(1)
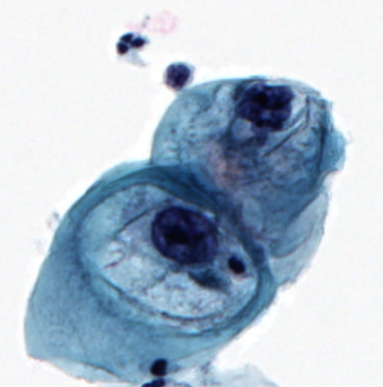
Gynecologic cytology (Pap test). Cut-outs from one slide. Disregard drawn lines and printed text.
Finding: LSIL
Category: epithelial cell abnormality, squamous
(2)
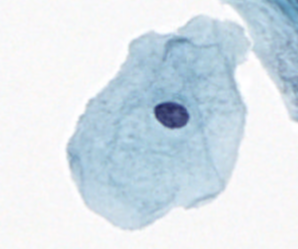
Finding: intermediate squamous cell(s)
Category: normal cellular component
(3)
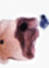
Finding: ASC-US
Category: epithelial cell abnormality, squamous
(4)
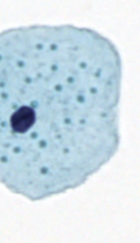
Finding: intermediate squamous cell(s)
Category: normal cellular component
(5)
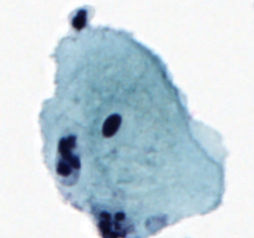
Finding: superficial squamous cell(s)
Category: normal cellular component